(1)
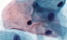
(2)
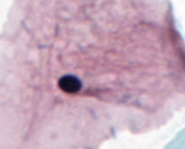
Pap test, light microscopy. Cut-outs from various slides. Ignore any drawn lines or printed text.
{"image_1": "superficial squamous cell(s)", "image_2": "superficial squamous cell(s)"}